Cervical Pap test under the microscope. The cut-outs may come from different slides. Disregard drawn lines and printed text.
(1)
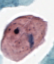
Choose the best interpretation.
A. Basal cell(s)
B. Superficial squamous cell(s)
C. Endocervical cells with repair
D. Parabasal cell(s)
B. Superficial squamous cell(s)
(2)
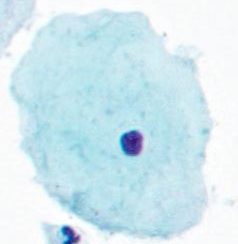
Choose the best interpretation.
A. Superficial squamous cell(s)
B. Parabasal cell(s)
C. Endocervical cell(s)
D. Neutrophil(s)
A. Superficial squamous cell(s)
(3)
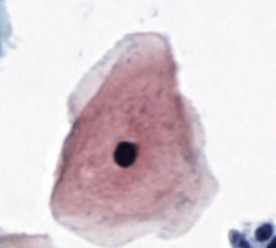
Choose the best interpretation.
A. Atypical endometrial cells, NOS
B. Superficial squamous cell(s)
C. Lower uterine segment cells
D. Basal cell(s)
B. Superficial squamous cell(s)